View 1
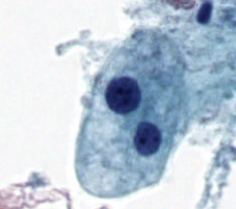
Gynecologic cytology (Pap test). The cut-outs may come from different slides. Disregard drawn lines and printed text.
Seen here: parabasal cell(s) (category: normal cellular component).
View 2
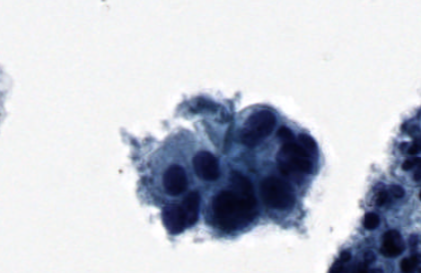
Seen here: endocervical glandular cell(s) (category: normal cellular component).
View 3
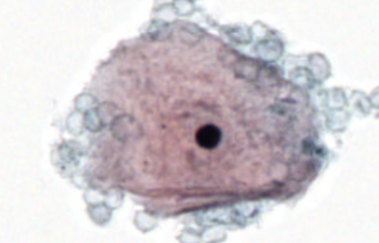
This shows superficial squamous cell(s).